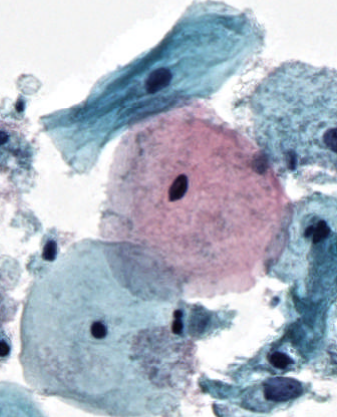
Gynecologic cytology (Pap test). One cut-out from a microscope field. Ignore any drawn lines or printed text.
Superficial squamous cell(s). Category: normal cellular component.